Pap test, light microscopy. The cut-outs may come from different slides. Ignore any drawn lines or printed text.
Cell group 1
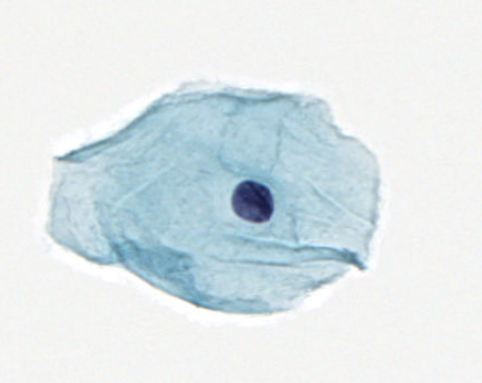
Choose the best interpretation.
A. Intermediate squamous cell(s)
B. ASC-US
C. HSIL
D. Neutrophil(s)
A. Intermediate squamous cell(s)
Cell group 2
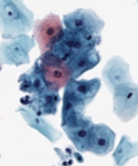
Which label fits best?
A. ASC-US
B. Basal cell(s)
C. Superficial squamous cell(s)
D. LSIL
C. Superficial squamous cell(s)
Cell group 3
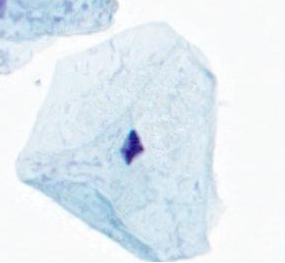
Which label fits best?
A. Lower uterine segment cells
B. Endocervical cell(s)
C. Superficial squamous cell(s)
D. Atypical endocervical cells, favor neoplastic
C. Superficial squamous cell(s)